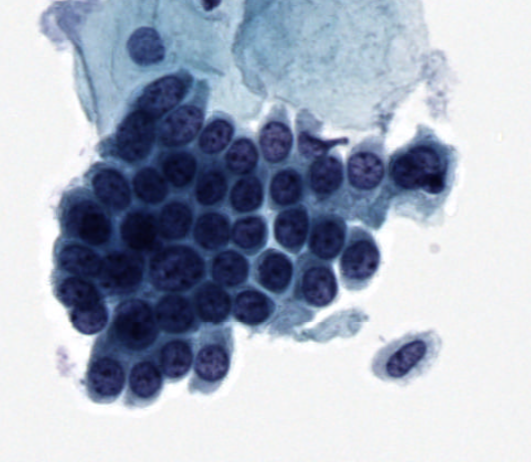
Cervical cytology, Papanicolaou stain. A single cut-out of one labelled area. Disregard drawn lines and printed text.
Seen here: endocervical glandular cell(s) (category: normal cellular component).